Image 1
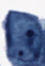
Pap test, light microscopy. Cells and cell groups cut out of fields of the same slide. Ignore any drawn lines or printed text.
This shows Gardnerella vaginalis (shift in flora suggestive of bacterial vaginosis).
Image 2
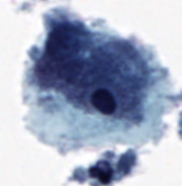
Seen here: Gardnerella vaginalis (shift in flora suggestive of bacterial vaginosis) (category: organism).
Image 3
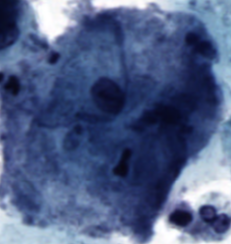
Gardnerella vaginalis (shift in flora suggestive of bacterial vaginosis).
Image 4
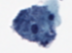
Gardnerella vaginalis (shift in flora suggestive of bacterial vaginosis).
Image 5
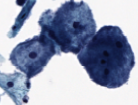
Gardnerella vaginalis (shift in flora suggestive of bacterial vaginosis). Category: organism.